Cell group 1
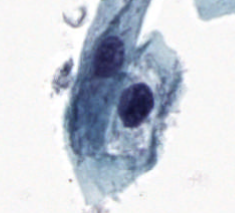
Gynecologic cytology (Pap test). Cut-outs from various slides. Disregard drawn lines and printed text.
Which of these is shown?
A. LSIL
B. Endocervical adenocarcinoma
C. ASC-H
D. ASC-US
A. LSIL
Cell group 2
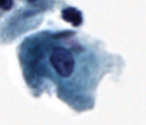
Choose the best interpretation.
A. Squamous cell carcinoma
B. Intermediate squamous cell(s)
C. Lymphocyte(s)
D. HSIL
B. Intermediate squamous cell(s)